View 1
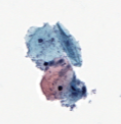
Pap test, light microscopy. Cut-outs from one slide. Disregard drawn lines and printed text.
Finding: shift in flora suggestive of bacterial vaginosis
Category: organism
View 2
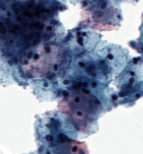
Finding: shift in flora suggestive of bacterial vaginosis
Category: organism